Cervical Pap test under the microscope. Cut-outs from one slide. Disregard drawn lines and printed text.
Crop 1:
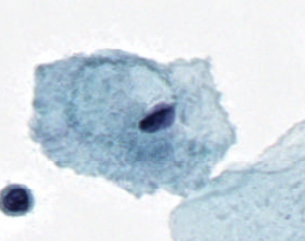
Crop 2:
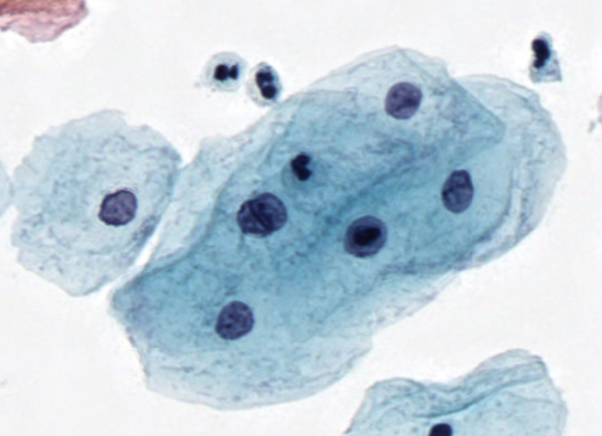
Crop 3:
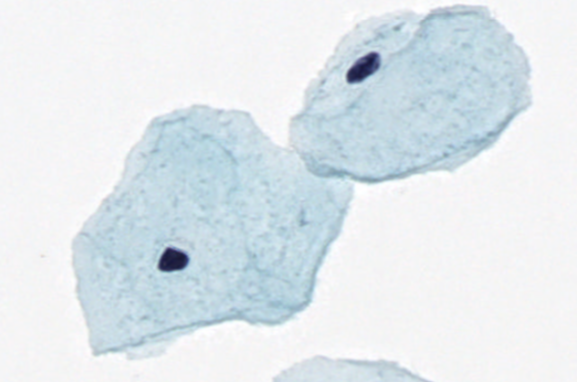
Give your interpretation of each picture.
Crop 1: superficial squamous cell(s)
Crop 2: intermediate squamous cell(s)
Crop 3: superficial squamous cell(s)